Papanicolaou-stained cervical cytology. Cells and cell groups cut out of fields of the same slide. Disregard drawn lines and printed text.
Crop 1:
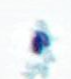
{"finding": "neutrophil(s)"}
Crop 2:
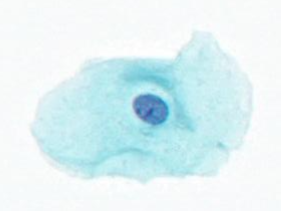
{"finding": "intermediate squamous cell(s)", "category": "normal cellular component"}
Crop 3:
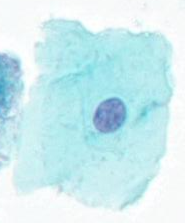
{"finding": "intermediate squamous cell(s)", "category": "normal cellular component"}
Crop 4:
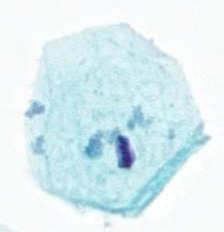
{"finding": "superficial squamous cell(s)", "category": "normal cellular component"}
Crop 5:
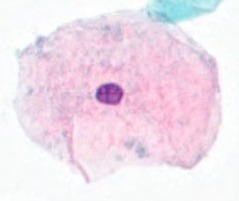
{"finding": "superficial squamous cell(s)", "category": "normal cellular component"}